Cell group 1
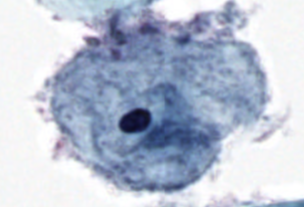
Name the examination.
Gynecologic cytology (Pap test).
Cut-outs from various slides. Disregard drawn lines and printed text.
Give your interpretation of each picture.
The finding here is shift in flora suggestive of bacterial vaginosis.
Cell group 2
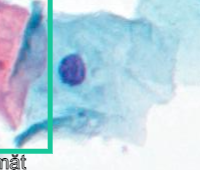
The finding here is intermediate squamous cell(s).
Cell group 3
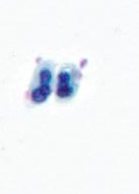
Interpretation: polymorphonuclear neutrophil(s).
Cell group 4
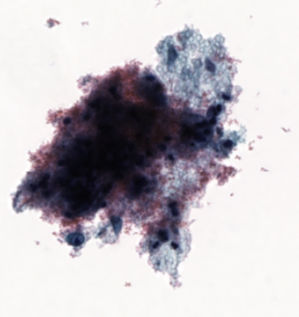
The finding here is squamous cell carcinoma (SCC).